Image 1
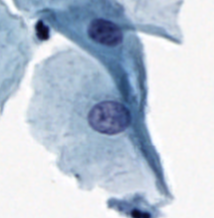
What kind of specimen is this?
Pap test, light microscopy.
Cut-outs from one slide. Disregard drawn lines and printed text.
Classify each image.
Seen here: intermediate squamous cell(s) (category: normal cellular component).
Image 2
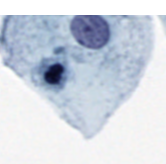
The finding here is intermediate squamous cell(s).
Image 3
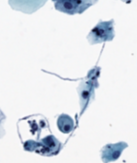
The finding here is fungal organisms morphologically consistent with Candida spp.
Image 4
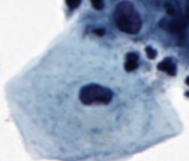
Read as intermediate squamous cell(s).
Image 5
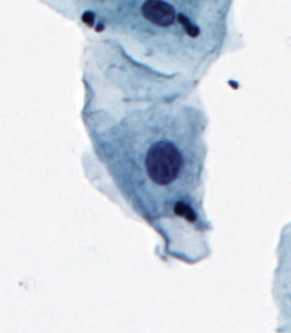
Intermediate squamous cell(s). Category: normal cellular component.
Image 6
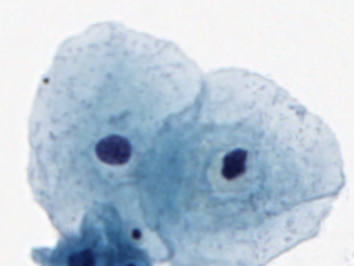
Interpretation: intermediate squamous cell(s).
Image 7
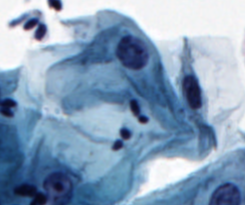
This shows intermediate squamous cell(s).
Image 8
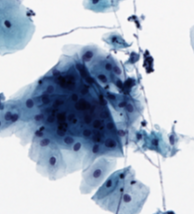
Interpretation: fungal organisms morphologically consistent with Candida spp.